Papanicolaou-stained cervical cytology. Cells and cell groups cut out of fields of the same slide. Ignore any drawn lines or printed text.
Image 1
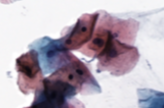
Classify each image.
Interpretation: Candida spp.
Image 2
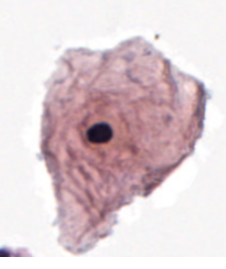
Read as superficial squamous cell(s).
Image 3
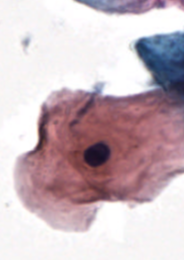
Seen here: superficial squamous cell(s) (category: normal cellular component).
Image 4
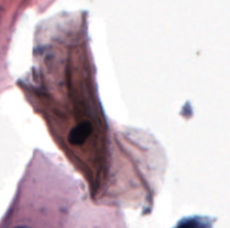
Superficial squamous cell(s). Category: normal cellular component.
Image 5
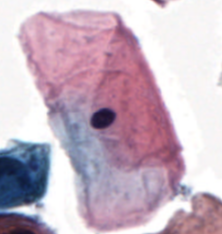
Superficial squamous cell(s).